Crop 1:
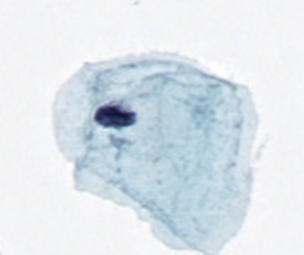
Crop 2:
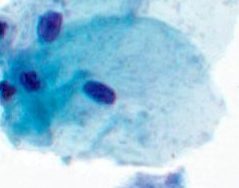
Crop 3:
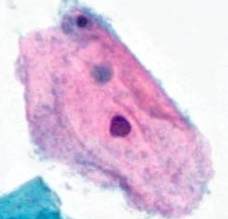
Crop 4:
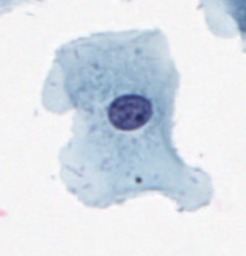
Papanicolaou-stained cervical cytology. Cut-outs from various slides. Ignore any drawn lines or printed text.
Crop 1: superficial squamous cell(s)
Crop 2: intermediate squamous cell(s)
Crop 3: superficial squamous cell(s)
Crop 4: intermediate squamous cell(s)